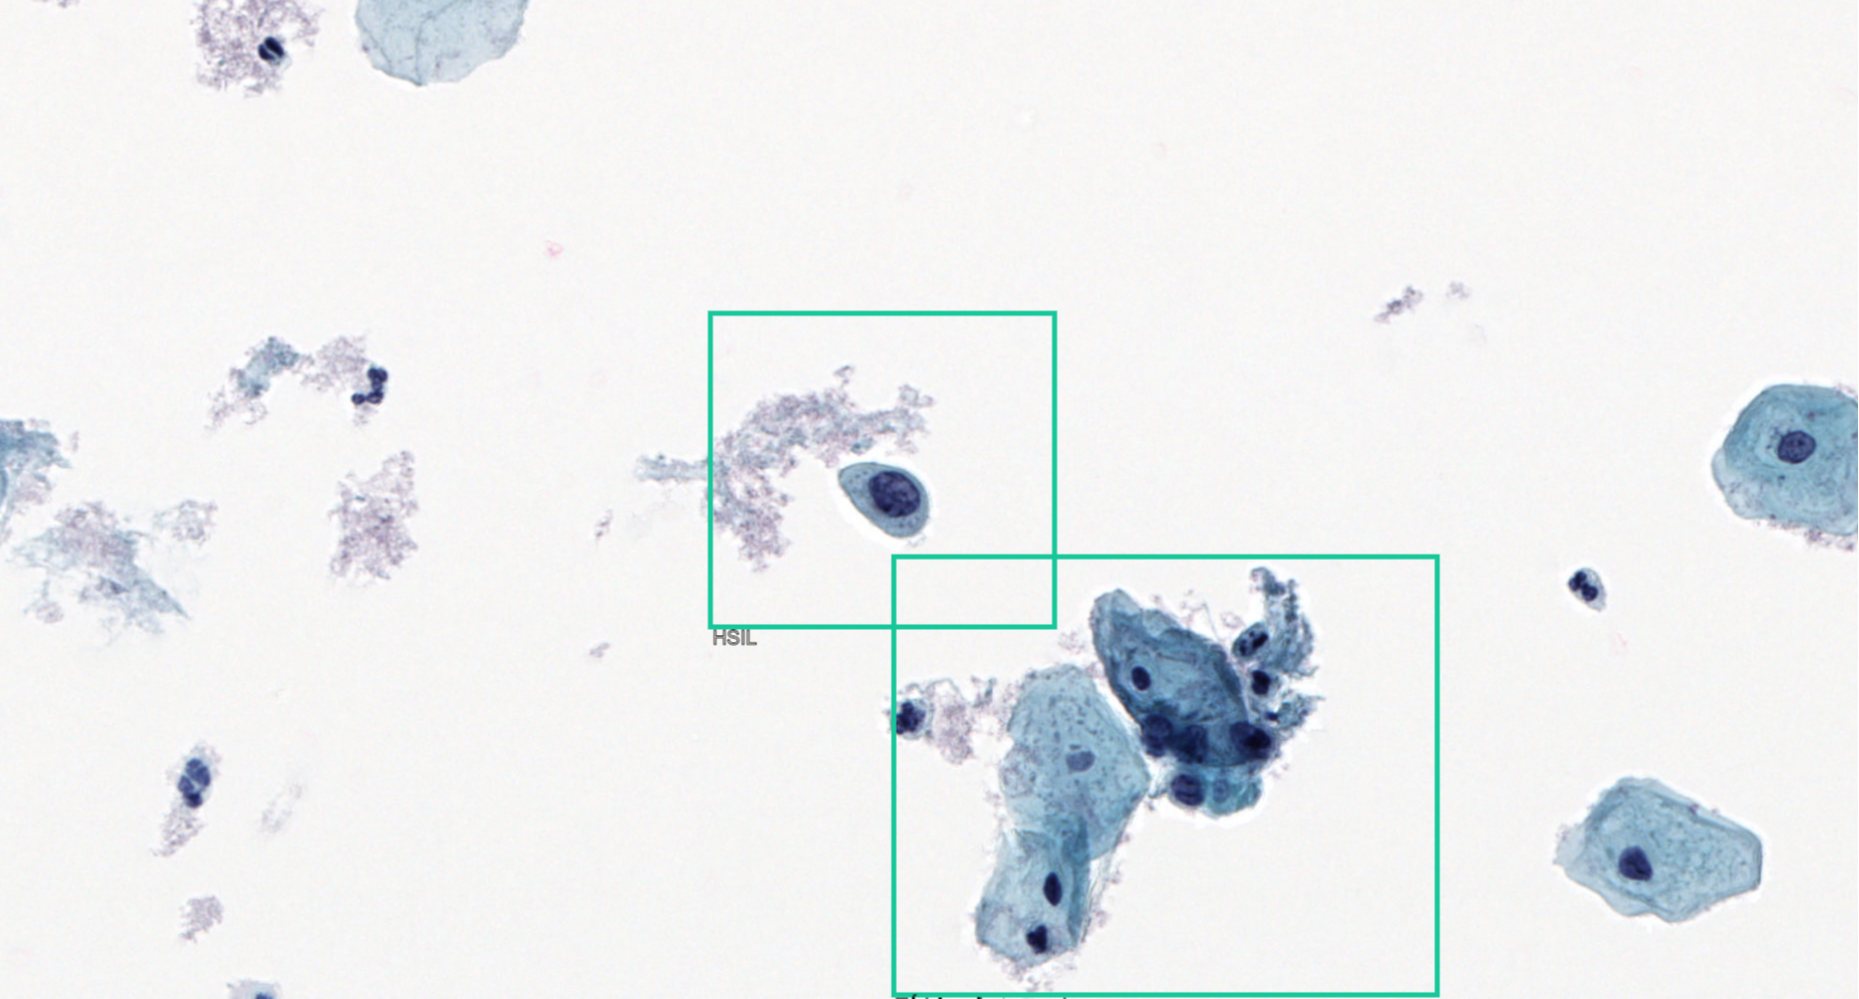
Gynecologic cytology (Pap test).
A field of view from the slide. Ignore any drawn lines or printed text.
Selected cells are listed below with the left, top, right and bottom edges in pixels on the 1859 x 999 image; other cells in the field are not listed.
1. Polymorphonuclear neutrophil(s): left=252, top=300, right=584, bottom=537
2. HSIL: left=711, top=314, right=1055, bottom=627